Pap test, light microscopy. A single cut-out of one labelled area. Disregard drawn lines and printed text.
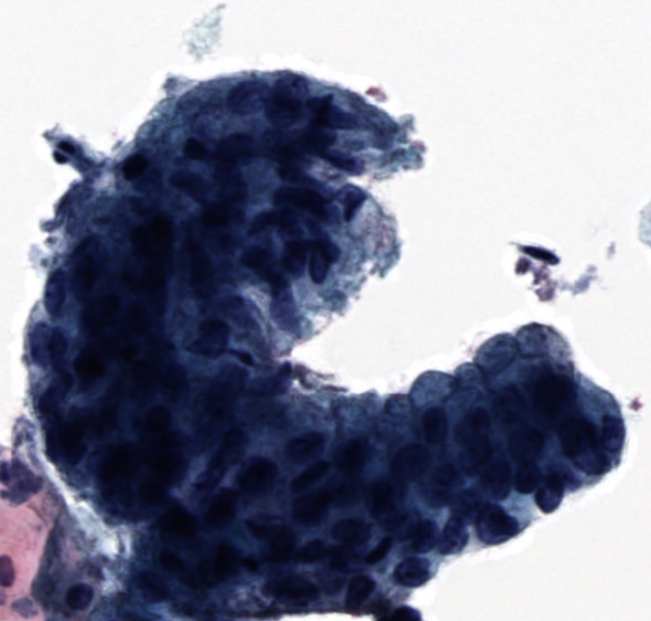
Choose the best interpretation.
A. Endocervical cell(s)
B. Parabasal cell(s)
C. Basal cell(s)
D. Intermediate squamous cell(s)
A. Endocervical cell(s)